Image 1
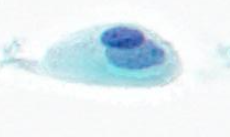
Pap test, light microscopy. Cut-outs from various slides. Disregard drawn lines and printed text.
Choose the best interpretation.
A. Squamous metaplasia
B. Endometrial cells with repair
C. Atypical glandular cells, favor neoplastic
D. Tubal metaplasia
A. Squamous metaplasia
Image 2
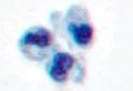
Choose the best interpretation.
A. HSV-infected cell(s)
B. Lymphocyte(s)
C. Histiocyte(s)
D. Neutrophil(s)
D. Neutrophil(s)